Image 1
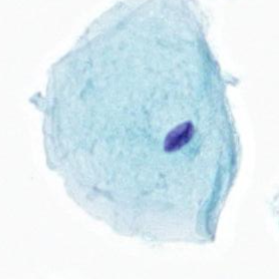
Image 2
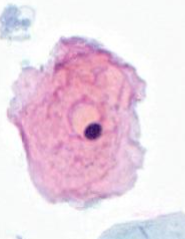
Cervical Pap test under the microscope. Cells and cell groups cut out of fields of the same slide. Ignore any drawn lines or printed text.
Image 1: superficial squamous cell(s)
Image 2: superficial squamous cell(s)